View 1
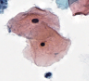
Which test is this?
Cervical cytology, Papanicolaou stain.
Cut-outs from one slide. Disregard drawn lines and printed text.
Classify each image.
Superficial squamous cell(s). Category: normal cellular component.
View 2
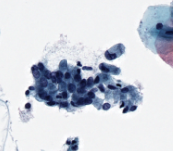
Interpretation: endocervical cell(s).
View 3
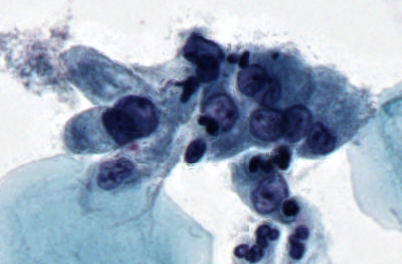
Endocervical cell(s).